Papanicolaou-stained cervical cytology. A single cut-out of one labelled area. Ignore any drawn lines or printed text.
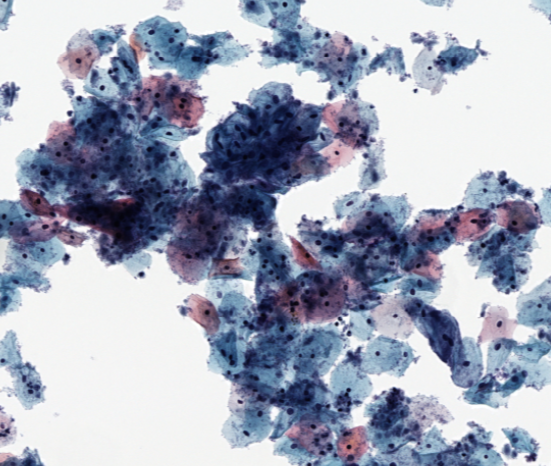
Finding: Gardnerella vaginalis
Category: organism